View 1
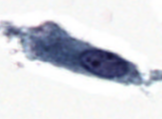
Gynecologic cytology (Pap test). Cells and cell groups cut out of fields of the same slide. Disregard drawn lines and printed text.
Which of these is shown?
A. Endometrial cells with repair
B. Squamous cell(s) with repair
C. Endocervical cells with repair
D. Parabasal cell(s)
C. Endocervical cells with repair
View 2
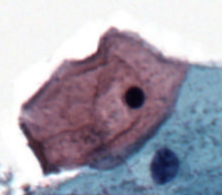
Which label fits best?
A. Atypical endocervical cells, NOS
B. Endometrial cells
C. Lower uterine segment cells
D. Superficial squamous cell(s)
D. Superficial squamous cell(s)
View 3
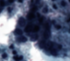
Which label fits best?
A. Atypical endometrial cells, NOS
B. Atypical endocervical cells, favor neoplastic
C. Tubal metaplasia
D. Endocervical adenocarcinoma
A. Atypical endometrial cells, NOS